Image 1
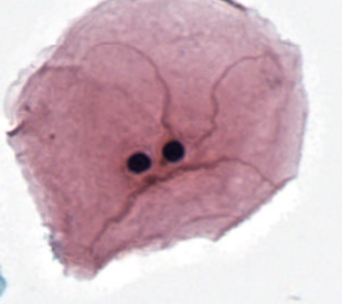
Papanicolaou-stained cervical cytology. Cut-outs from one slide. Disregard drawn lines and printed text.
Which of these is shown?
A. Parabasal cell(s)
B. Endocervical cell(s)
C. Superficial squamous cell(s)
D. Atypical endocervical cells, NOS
C. Superficial squamous cell(s)
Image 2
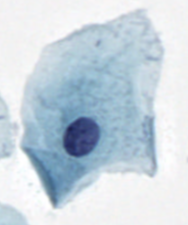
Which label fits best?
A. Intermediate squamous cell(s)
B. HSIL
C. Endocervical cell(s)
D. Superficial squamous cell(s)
A. Intermediate squamous cell(s)
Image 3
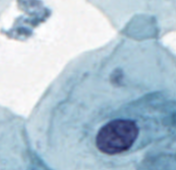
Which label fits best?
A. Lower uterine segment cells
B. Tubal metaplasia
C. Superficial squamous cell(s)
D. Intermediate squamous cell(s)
D. Intermediate squamous cell(s)